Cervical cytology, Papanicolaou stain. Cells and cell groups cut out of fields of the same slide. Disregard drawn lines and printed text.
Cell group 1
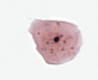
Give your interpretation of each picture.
Superficial squamous cell(s). Category: normal cellular component.
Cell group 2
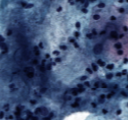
The finding here is neutrophil(s).
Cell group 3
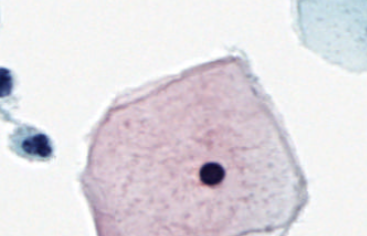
The finding here is superficial squamous cell(s).
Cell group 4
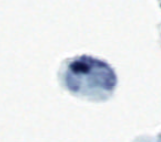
This shows neutrophil(s).